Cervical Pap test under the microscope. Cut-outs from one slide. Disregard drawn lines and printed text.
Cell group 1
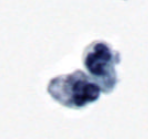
The finding here is polymorphonuclear neutrophil(s).
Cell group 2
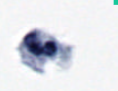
Interpretation: polymorphonuclear neutrophil(s).
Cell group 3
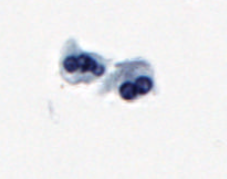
This shows polymorphonuclear neutrophil(s).
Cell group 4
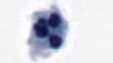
Polymorphonuclear neutrophil(s).